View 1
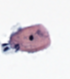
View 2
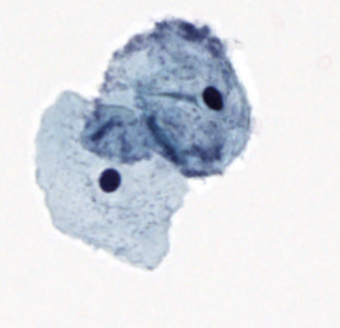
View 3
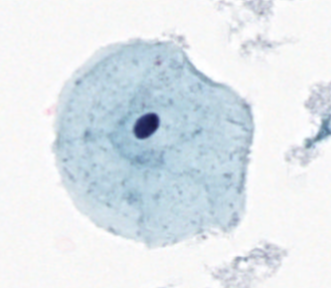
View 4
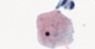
Cervical Pap test under the microscope.
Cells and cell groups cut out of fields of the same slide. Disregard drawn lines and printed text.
View 1: superficial squamous cell(s)
View 2: superficial squamous cell(s)
View 3: superficial squamous cell(s)
View 4: superficial squamous cell(s)